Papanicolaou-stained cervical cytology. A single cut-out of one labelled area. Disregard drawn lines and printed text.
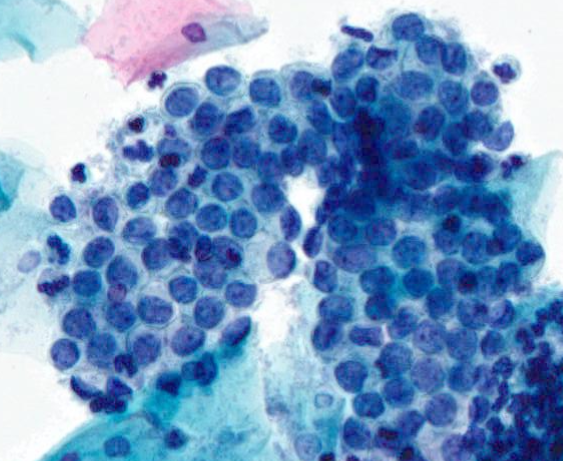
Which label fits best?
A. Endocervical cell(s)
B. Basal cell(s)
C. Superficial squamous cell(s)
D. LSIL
A. Endocervical cell(s)